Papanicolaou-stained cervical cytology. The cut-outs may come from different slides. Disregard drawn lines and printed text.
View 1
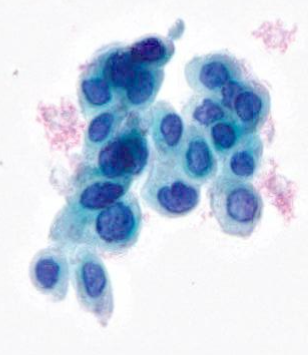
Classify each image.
HSIL. Category: epithelial cell abnormality, squamous.
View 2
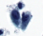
The finding here is atypical squamous cells, cannot exclude HSIL (ASC-H).
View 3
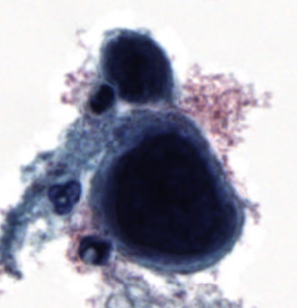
Cellular changes consistent with herpes simplex virus.
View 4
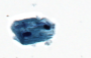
Seen here: squamous metaplasia (category: non-neoplastic finding).
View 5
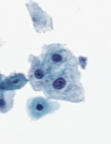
Seen here: squamous cell(s) with repair (category: non-neoplastic finding).